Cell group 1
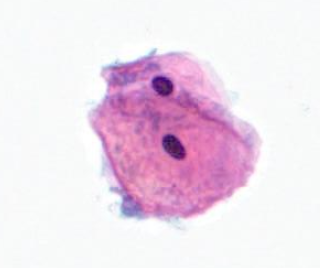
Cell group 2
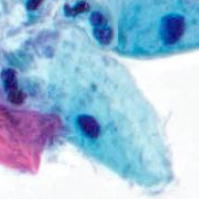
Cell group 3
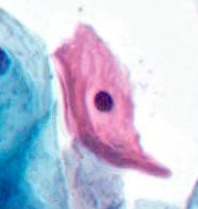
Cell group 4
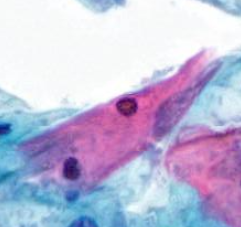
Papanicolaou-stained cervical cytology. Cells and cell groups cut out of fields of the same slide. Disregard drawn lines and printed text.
Cell group 1: superficial squamous cell(s)
Cell group 2: superficial squamous cell(s)
Cell group 3: superficial squamous cell(s)
Cell group 4: superficial squamous cell(s)